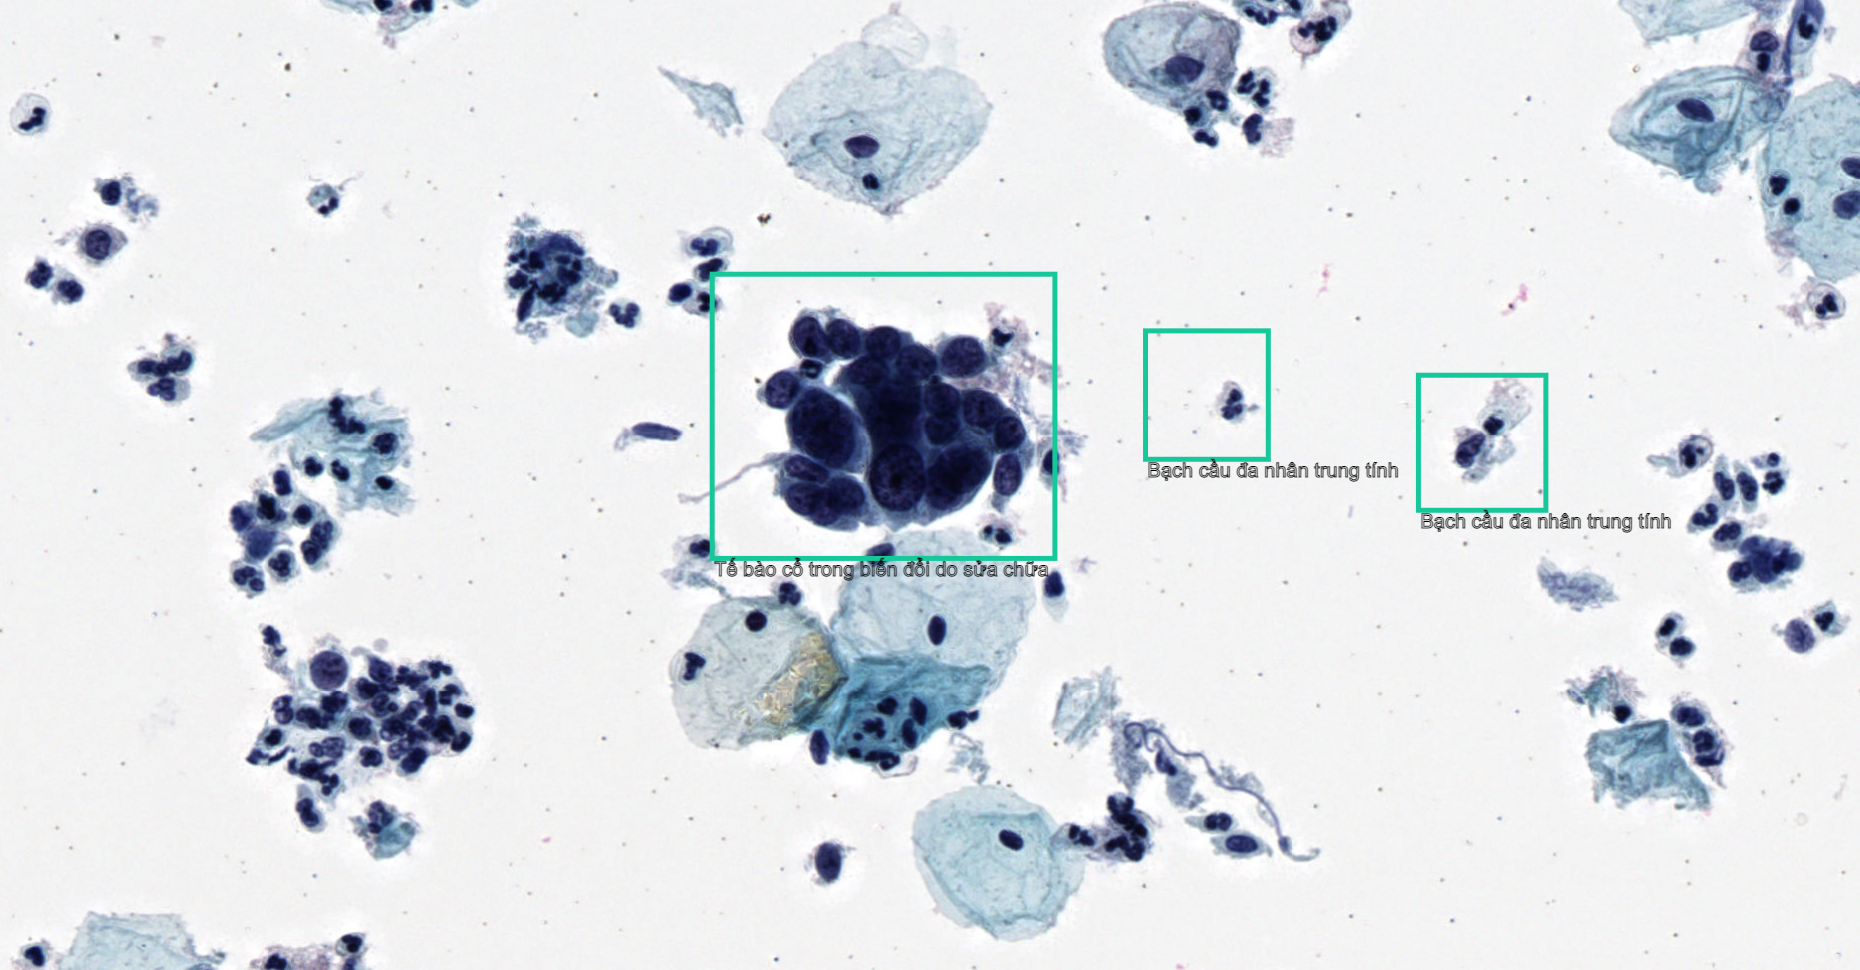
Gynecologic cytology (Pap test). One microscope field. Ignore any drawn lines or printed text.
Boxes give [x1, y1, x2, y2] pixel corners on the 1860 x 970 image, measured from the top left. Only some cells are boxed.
Neutrophil(s) at [123, 336, 238, 421]
Neutrophil(s) at [250, 135, 353, 251]
Neutrophil(s) at [258, 710, 456, 872]
Adenocarcinoma, NOS at [704, 222, 1103, 607]
Lymphocyte(s) at [761, 797, 880, 898]
Intermediate squamous cell(s) at [906, 768, 1116, 956]
Intermediate squamous cell(s) at [1081, 0, 1274, 163]
Neutrophil(s) at [1146, 331, 1268, 459]
Neutrophil(s) at [1214, 373, 1290, 468]
Neutrophil(s) at [1418, 375, 1546, 510]
Intermediate squamous cell(s) at [1598, 35, 1802, 247]
Neutrophil(s) at [1626, 591, 1738, 694]
Neutrophil(s) at [1686, 411, 1833, 521]